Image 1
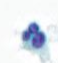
Cervical cytology, Papanicolaou stain.
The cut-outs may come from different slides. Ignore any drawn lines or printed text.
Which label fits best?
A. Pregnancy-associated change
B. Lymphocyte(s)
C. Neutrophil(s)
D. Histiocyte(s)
C. Neutrophil(s)
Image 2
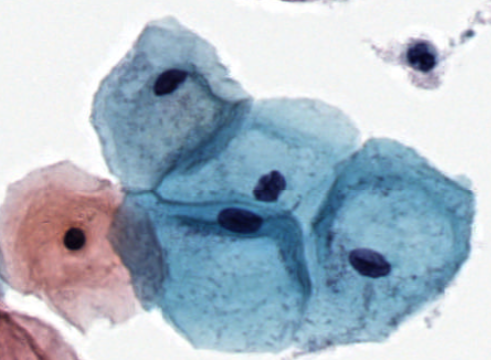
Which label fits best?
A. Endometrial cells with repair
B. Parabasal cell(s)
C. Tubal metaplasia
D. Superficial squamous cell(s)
D. Superficial squamous cell(s)